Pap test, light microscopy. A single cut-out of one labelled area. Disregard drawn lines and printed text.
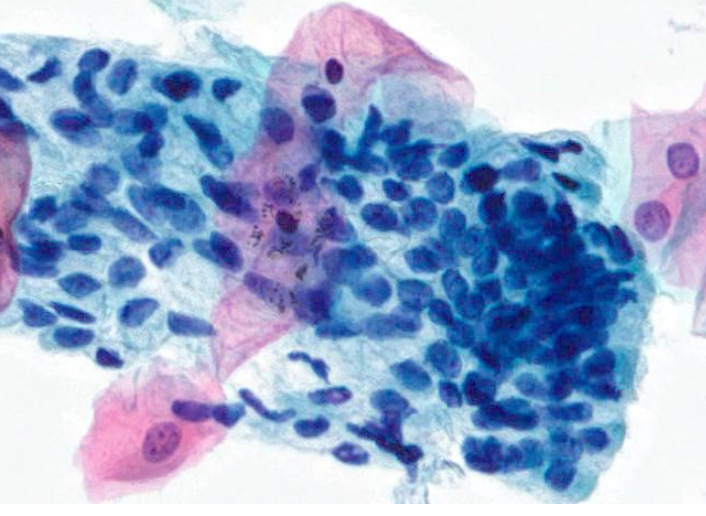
Endocervical cell(s).